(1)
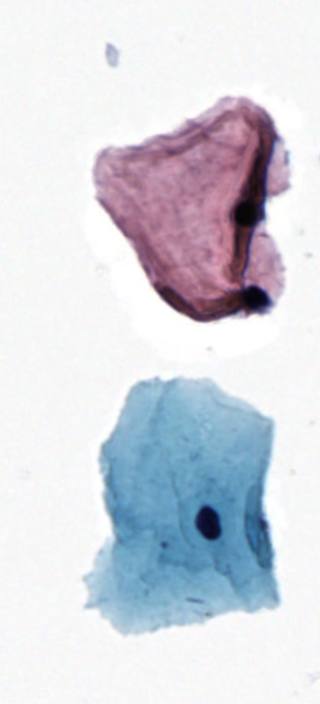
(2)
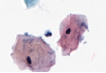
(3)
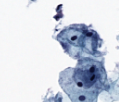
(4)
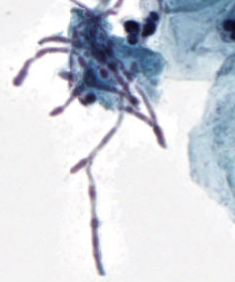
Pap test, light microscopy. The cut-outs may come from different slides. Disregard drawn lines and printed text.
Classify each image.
Image 1: superficial squamous cell(s)
Image 2: superficial squamous cell(s)
Image 3: Gardnerella vaginalis
Image 4: fungal organisms morphologically consistent with Candida spp.